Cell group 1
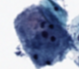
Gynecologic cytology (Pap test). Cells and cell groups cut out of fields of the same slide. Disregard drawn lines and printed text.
Finding: Gardnerella vaginalis (shift in flora suggestive of bacterial vaginosis)
Category: organism
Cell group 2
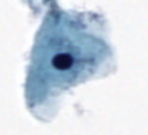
Finding: superficial squamous cell(s)
Category: normal cellular component
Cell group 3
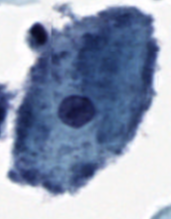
Finding: Gardnerella vaginalis (shift in flora suggestive of bacterial vaginosis)
Category: organism
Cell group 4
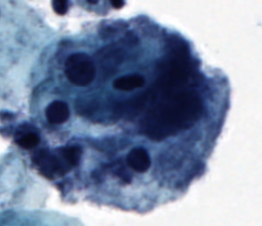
Finding: Gardnerella vaginalis (shift in flora suggestive of bacterial vaginosis)
Category: organism
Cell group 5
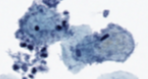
Finding: Gardnerella vaginalis (shift in flora suggestive of bacterial vaginosis)
Category: organism
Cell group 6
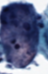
Finding: Gardnerella vaginalis (shift in flora suggestive of bacterial vaginosis)
Category: organism
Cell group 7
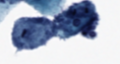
Finding: Gardnerella vaginalis (shift in flora suggestive of bacterial vaginosis)
Category: organism
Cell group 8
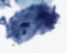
Finding: Gardnerella vaginalis (shift in flora suggestive of bacterial vaginosis)
Category: organism